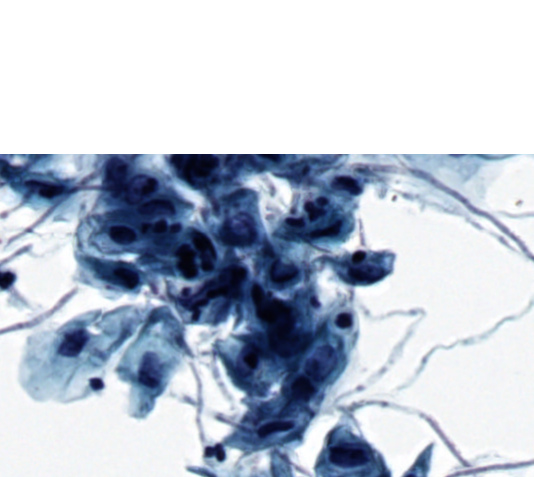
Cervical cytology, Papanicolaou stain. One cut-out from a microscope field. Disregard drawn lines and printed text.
Candida spp.